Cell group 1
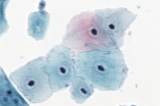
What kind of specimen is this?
Cervical Pap test under the microscope.
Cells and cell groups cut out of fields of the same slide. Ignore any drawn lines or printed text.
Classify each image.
Read as superficial squamous cell(s).
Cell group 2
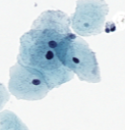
Interpretation: superficial squamous cell(s).